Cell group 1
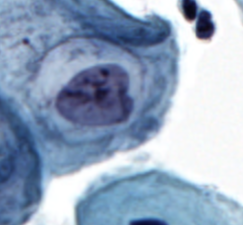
Papanicolaou-stained cervical cytology.
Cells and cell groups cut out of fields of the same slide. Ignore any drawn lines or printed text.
Seen here: low-grade squamous intraepithelial lesion (LSIL) (category: epithelial cell abnormality, squamous).
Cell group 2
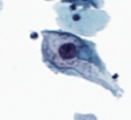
Low-grade squamous intraepithelial lesion (LSIL).